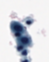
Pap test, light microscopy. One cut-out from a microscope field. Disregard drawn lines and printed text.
This shows parabasal cell(s).